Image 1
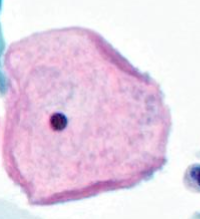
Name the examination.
Pap test, light microscopy.
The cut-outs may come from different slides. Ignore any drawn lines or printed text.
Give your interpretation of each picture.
The finding here is superficial squamous cell(s).
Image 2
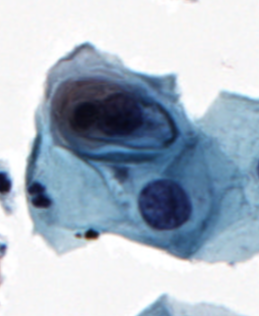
This shows LSIL.
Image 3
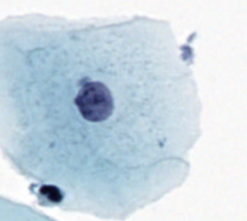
Intermediate squamous cell(s). Category: normal cellular component.
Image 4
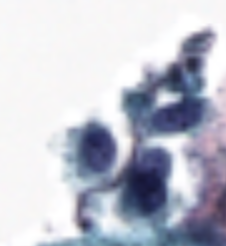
This shows endocervical glandular cell(s).
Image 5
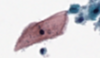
Seen here: superficial squamous cell(s) (category: normal cellular component).